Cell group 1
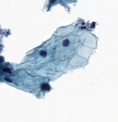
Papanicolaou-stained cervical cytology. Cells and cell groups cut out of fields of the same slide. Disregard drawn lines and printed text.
Interpretation: superficial squamous cell(s).
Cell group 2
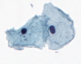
Superficial squamous cell(s).
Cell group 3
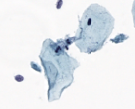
Seen here: superficial squamous cell(s) (category: normal cellular component).
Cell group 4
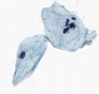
This shows superficial squamous cell(s).
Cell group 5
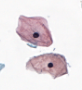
Superficial squamous cell(s).
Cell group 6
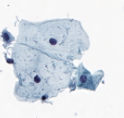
Superficial squamous cell(s).
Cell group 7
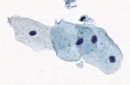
This shows superficial squamous cell(s).
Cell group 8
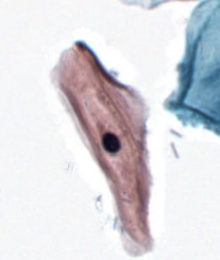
Seen here: superficial squamous cell(s) (category: normal cellular component).